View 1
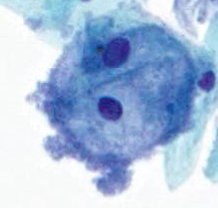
Cervical cytology, Papanicolaou stain.
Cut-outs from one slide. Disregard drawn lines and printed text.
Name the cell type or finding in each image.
Gardnerella vaginalis (shift in flora suggestive of bacterial vaginosis).
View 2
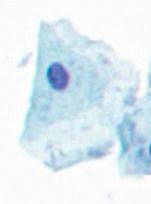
Intermediate squamous cell(s). Category: normal cellular component.
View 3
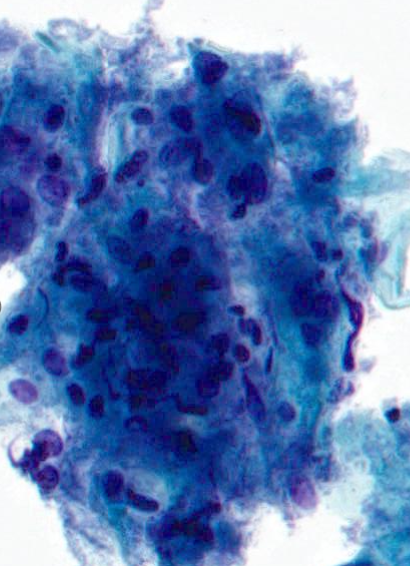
Interpretation: Gardnerella vaginalis (shift in flora suggestive of bacterial vaginosis).